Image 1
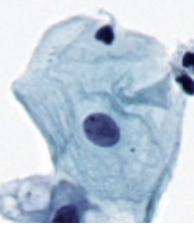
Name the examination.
Papanicolaou-stained cervical cytology.
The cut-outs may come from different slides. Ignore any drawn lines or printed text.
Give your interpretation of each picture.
Read as intermediate squamous cell(s).
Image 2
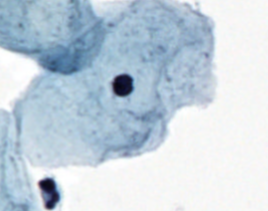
Superficial squamous cell(s). Category: normal cellular component.
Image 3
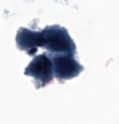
Seen here: HSV-infected cell(s) (category: organism).
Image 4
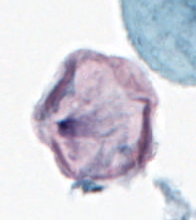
Superficial squamous cell(s).